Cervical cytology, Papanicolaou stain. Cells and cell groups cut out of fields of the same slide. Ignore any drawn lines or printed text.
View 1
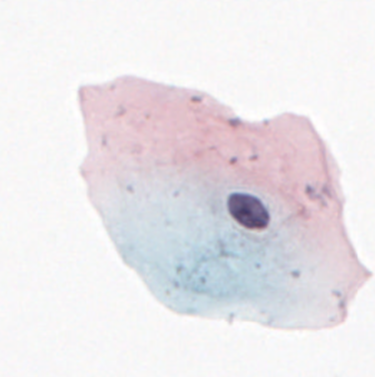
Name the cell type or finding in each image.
This shows superficial squamous cell(s).
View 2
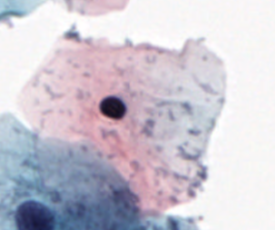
Superficial squamous cell(s).
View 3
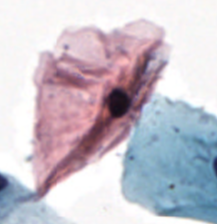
Seen here: superficial squamous cell(s) (category: normal cellular component).
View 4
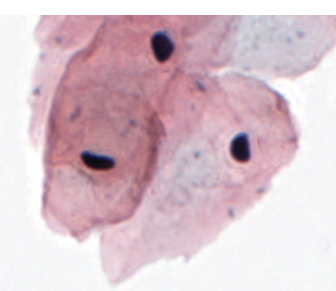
Superficial squamous cell(s).